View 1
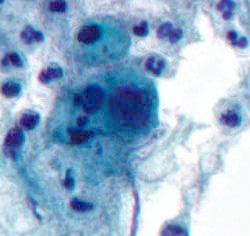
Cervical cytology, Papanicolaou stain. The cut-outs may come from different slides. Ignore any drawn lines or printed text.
The finding here is ASC-H.
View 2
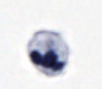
Read as polymorphonuclear neutrophil(s).
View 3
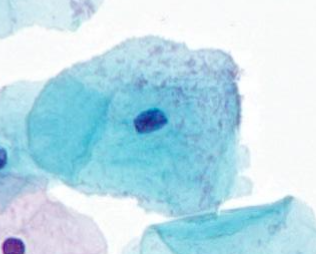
The finding here is intermediate squamous cell(s).
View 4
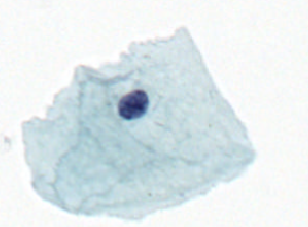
Read as intermediate squamous cell(s).
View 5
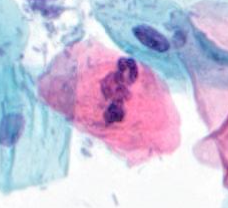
Seen here: superficial squamous cell(s) (category: normal cellular component).
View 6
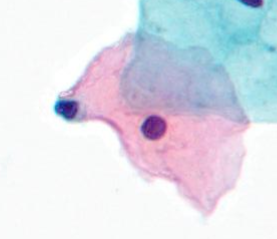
Read as superficial squamous cell(s).
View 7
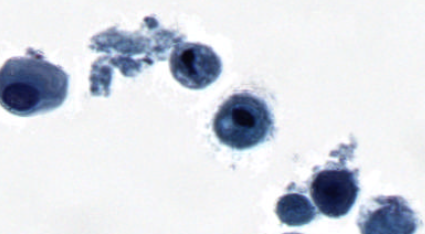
Read as basal cell(s).
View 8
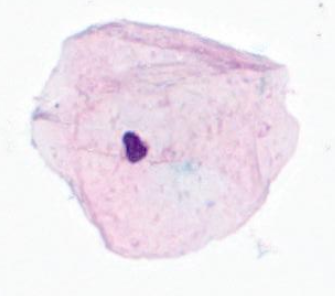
Read as superficial squamous cell(s).